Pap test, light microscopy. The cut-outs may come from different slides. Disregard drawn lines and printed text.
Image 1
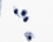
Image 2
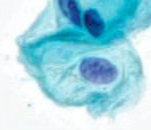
Image 1: neutrophil(s)
Image 2: LSIL